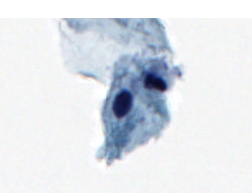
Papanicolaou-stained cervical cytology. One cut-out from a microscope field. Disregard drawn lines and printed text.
Finding: intermediate squamous cell(s)
Category: normal cellular component